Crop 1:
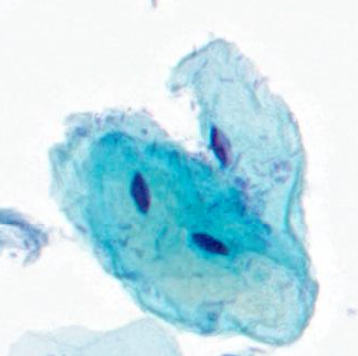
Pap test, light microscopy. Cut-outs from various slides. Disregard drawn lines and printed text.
Seen here: superficial squamous cell(s) (category: normal cellular component).
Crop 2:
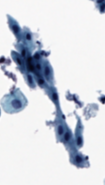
Squamous metaplasia.
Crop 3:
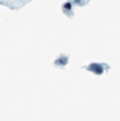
Interpretation: Trichomonas vaginalis.
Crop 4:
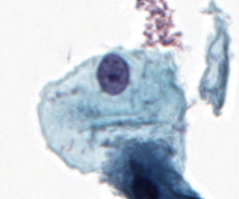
Intermediate squamous cell(s).
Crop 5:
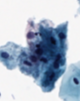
The finding here is squamous metaplasia.
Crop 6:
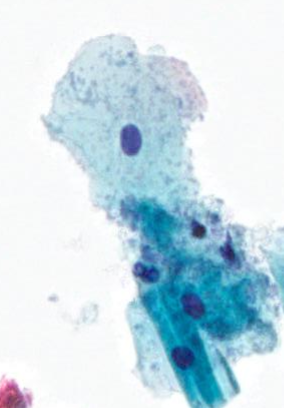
This shows Gardnerella vaginalis.